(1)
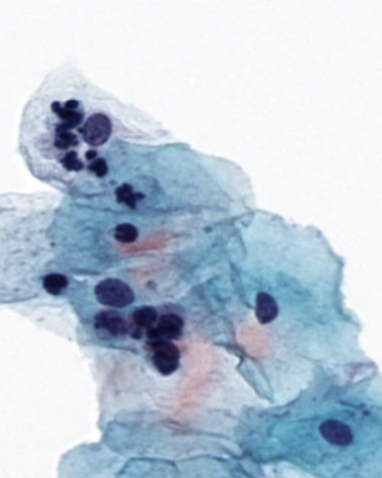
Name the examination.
Papanicolaou-stained cervical cytology.
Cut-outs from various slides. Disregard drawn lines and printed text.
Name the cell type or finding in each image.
Seen here: intermediate squamous cell(s) (category: normal cellular component).
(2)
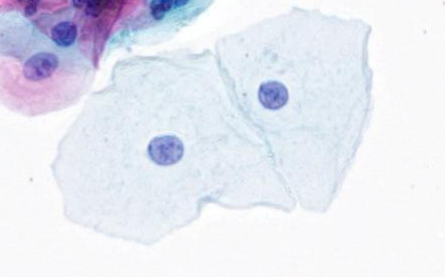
This shows intermediate squamous cell(s).
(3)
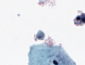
Read as Trichomonas vaginalis.
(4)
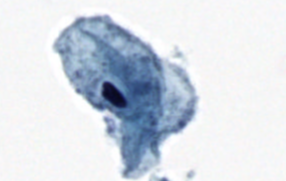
This shows superficial squamous cell(s).
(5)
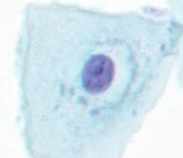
This shows superficial squamous cell(s).
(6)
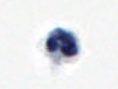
Read as neutrophil(s).
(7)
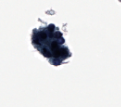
The finding here is HSIL.
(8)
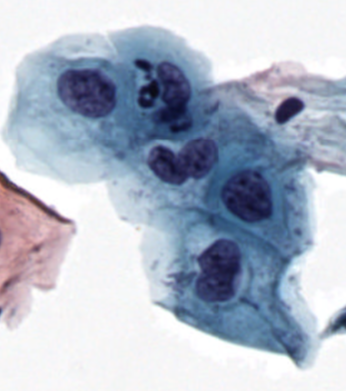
Low-grade squamous intraepithelial lesion (LSIL). Category: epithelial cell abnormality, squamous.